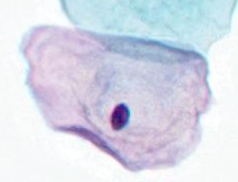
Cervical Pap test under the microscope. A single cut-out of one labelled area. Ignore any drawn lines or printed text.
Read as superficial squamous cell(s).